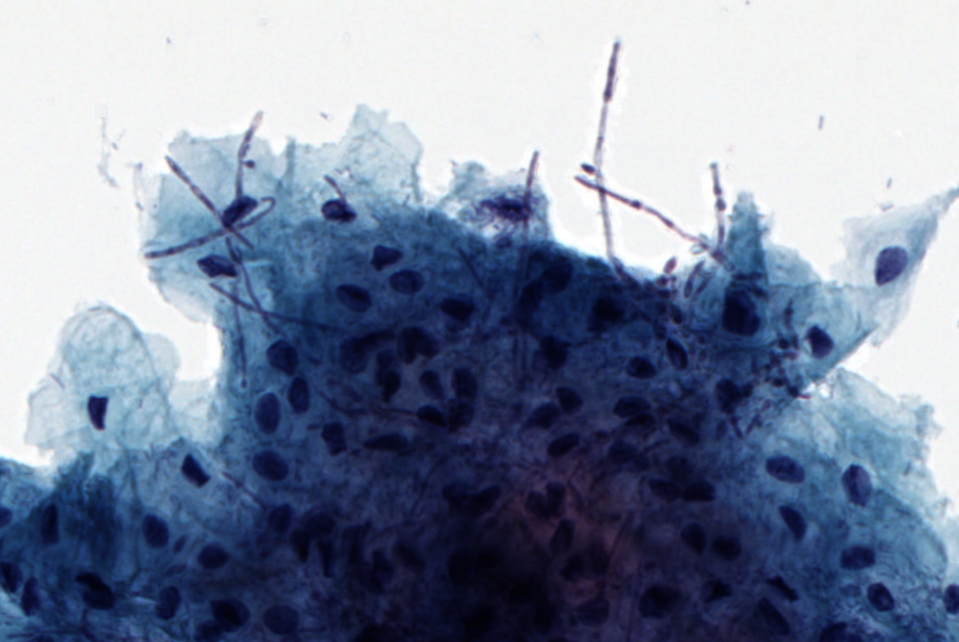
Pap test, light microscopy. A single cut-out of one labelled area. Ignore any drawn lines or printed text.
{"finding": "Candida spp.", "category": "organism"}